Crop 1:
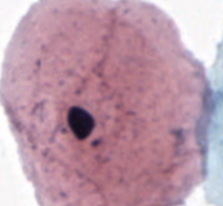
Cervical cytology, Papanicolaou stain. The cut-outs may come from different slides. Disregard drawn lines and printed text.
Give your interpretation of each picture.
The finding here is superficial squamous cell(s).
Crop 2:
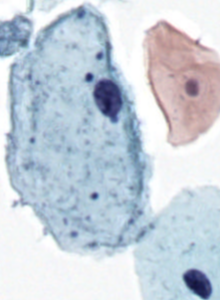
Interpretation: intermediate squamous cell(s).
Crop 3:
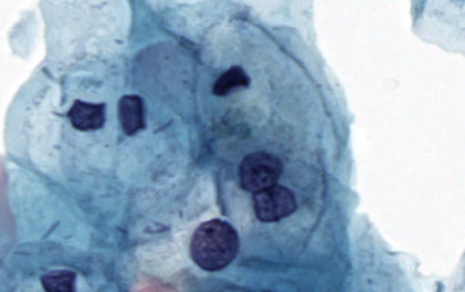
Interpretation: LSIL.
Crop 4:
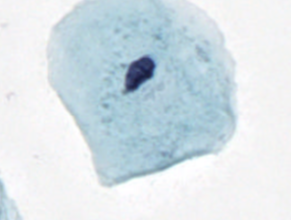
Seen here: intermediate squamous cell(s) (category: normal cellular component).